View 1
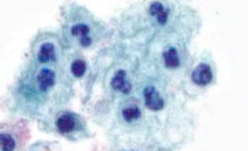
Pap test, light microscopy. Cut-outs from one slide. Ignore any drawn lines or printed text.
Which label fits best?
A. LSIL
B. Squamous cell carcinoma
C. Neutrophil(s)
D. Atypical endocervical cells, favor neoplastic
C. Neutrophil(s)
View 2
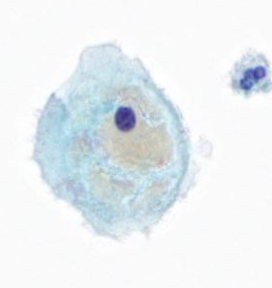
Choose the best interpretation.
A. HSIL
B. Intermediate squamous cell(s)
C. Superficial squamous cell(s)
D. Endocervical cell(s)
B. Intermediate squamous cell(s)